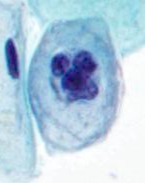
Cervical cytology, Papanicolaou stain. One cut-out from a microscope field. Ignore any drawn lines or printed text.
The finding here is low-grade squamous intraepithelial lesion (LSIL).